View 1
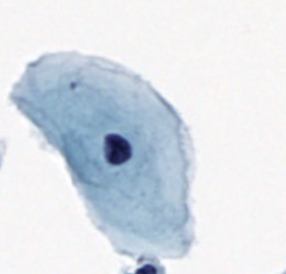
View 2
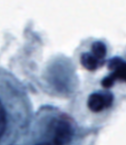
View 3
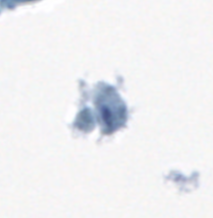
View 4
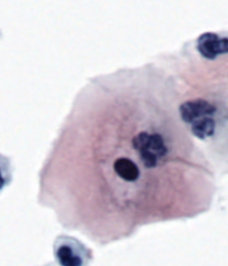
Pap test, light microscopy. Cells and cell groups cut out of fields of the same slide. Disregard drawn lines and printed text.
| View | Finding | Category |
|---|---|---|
| 1 | superficial squamous cell(s) | normal cellular component |
| 2 | Trichomonas vaginalis | organism |
| 3 | Trichomonas vaginalis | organism |
| 4 | superficial squamous cell(s) | normal cellular component |